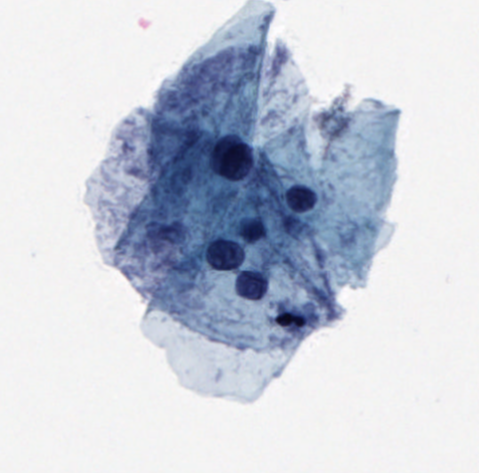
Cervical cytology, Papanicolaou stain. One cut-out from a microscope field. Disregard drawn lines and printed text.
The finding here is Gardnerella vaginalis (shift in flora suggestive of bacterial vaginosis).